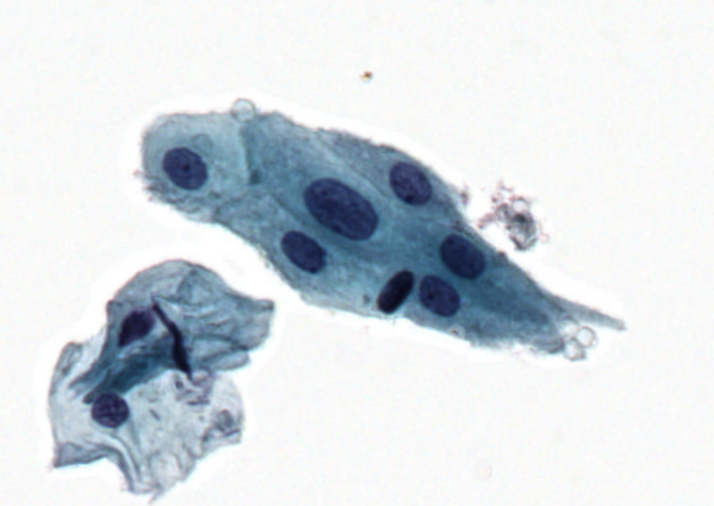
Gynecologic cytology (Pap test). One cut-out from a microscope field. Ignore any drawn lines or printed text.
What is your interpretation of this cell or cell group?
Seen here: squamous metaplasia (category: non-neoplastic finding).